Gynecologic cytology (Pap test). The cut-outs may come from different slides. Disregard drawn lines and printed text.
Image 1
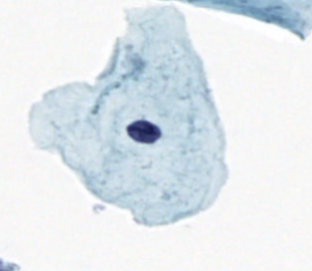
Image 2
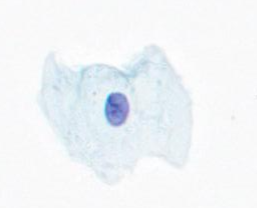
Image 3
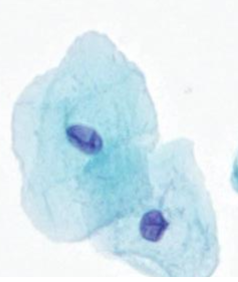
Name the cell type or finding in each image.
Image 1: intermediate squamous cell(s)
Image 2: intermediate squamous cell(s)
Image 3: intermediate squamous cell(s)